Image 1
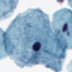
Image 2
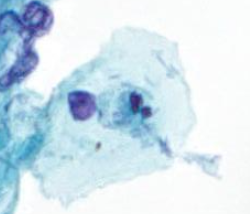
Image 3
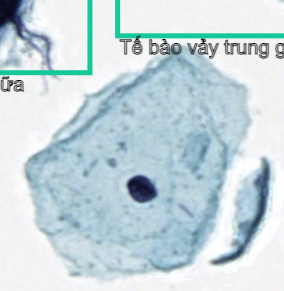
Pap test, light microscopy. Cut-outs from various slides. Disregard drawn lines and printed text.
{"image_1": "intermediate squamous cell(s)", "image_2": "superficial squamous cell(s)", "image_3": "intermediate squamous cell(s)"}